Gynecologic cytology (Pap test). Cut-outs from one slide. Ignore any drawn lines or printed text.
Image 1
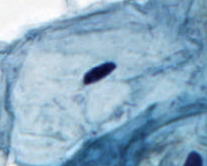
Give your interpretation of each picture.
The finding here is intermediate squamous cell(s).
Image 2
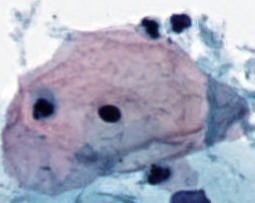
Seen here: keratotic change (category: non-neoplastic finding).